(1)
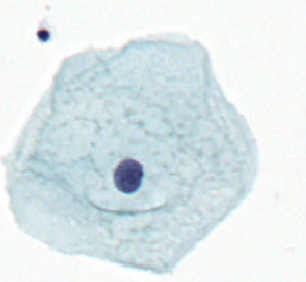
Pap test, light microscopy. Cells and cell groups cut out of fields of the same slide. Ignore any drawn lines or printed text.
Intermediate squamous cell(s).
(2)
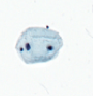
Seen here: intermediate squamous cell(s) (category: normal cellular component).
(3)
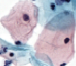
The finding here is superficial squamous cell(s).